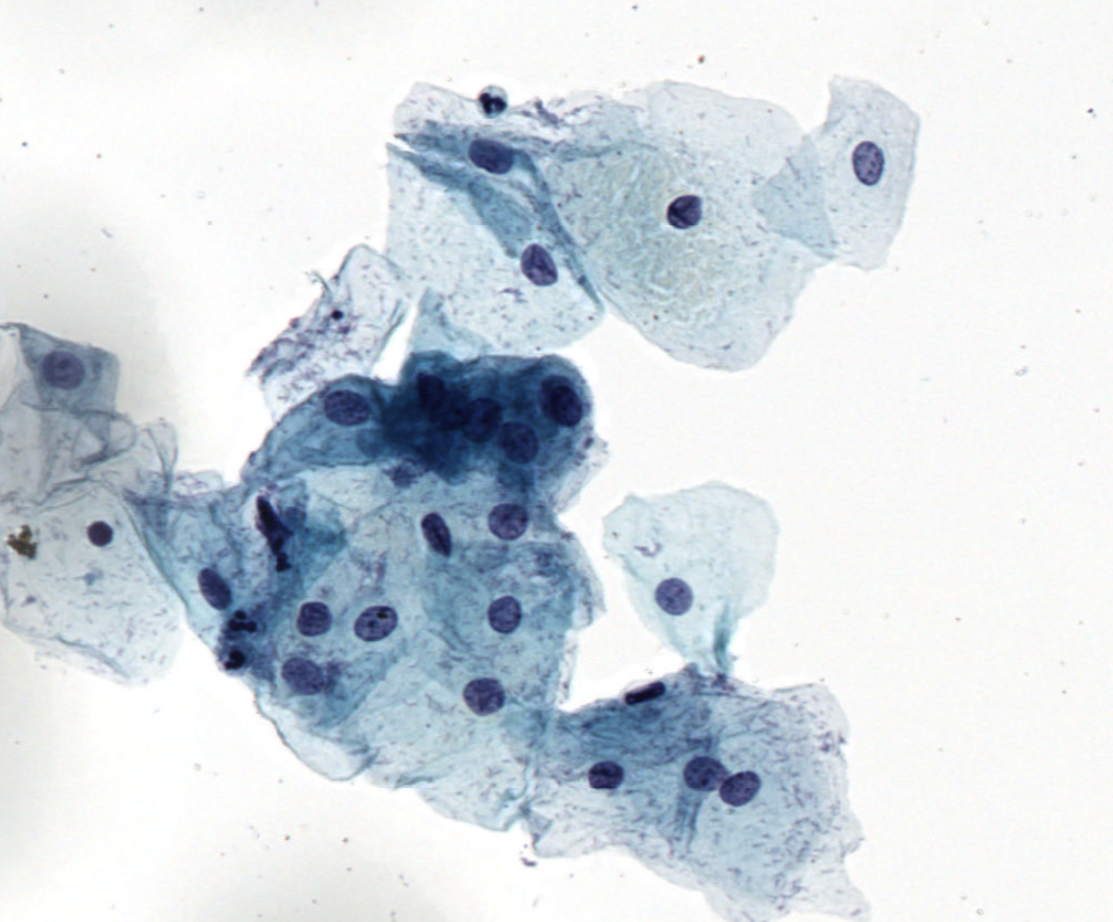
Papanicolaou-stained cervical cytology.
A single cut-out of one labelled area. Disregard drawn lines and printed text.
Finding: intermediate squamous cell(s)
Category: normal cellular component